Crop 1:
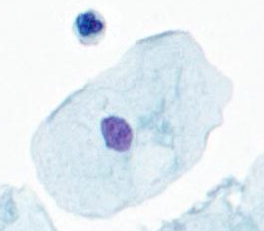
Pap test, light microscopy.
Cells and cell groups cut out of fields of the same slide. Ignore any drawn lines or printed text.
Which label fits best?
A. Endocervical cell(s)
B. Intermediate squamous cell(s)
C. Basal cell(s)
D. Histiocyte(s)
B. Intermediate squamous cell(s)
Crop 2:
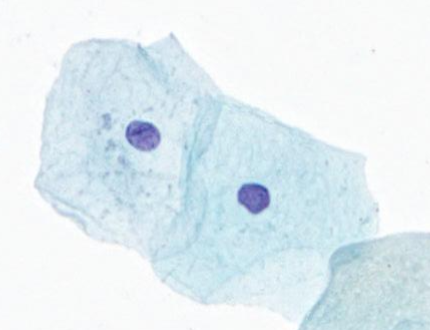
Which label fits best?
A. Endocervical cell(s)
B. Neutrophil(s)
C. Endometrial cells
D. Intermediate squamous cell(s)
D. Intermediate squamous cell(s)